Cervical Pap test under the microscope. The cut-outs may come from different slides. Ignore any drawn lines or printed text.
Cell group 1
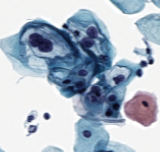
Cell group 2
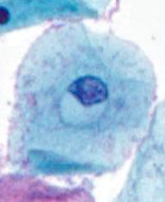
Cell group 1: low-grade squamous intraepithelial lesion (LSIL)
Cell group 2: squamous cell(s) with repair